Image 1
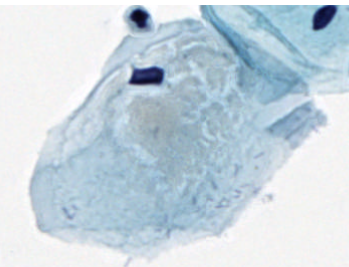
Papanicolaou-stained cervical cytology.
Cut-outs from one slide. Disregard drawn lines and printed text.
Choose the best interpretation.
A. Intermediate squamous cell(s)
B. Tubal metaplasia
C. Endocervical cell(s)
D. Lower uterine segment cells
A. Intermediate squamous cell(s)
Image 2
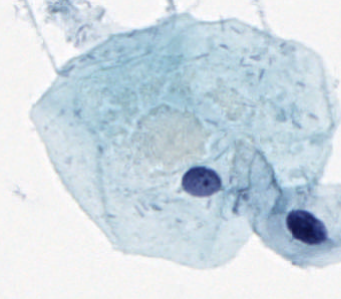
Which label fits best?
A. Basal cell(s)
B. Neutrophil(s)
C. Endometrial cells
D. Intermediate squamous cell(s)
D. Intermediate squamous cell(s)